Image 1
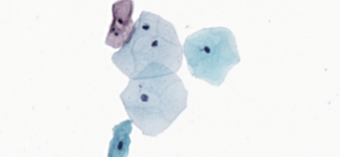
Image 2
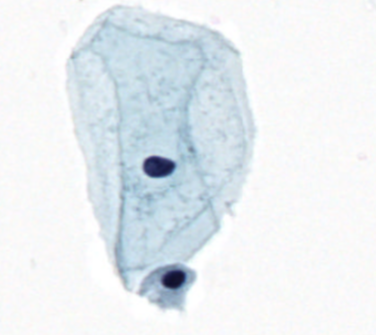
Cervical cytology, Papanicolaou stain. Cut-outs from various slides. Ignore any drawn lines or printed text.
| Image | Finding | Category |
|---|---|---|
| 1 | superficial squamous cell(s) | normal cellular component |
| 2 | superficial squamous cell(s) | normal cellular component |